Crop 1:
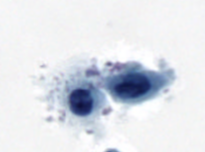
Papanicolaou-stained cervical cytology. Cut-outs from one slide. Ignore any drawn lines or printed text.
Interpretation: squamous metaplasia.
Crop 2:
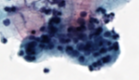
Interpretation: endocervical glandular cell(s).
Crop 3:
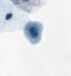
Parabasal cell(s). Category: normal cellular component.
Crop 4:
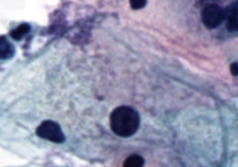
This shows intermediate squamous cell(s).
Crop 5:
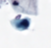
The finding here is squamous metaplasia.
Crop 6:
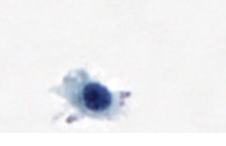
Read as histiocyte(s).